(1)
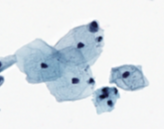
Gynecologic cytology (Pap test).
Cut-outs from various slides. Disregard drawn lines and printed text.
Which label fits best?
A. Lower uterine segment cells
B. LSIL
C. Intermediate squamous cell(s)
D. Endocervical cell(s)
C. Intermediate squamous cell(s)
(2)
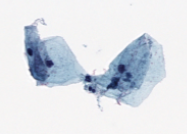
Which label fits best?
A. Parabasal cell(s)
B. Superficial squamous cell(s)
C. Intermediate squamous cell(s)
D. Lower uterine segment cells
C. Intermediate squamous cell(s)
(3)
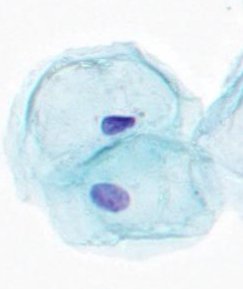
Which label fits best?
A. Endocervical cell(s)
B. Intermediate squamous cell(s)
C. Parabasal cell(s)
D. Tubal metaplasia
B. Intermediate squamous cell(s)